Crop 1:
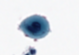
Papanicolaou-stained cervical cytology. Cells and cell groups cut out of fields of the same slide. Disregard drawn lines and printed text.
Read as parabasal cell(s).
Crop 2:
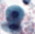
Read as squamous metaplasia.
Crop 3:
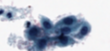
This shows squamous metaplasia.
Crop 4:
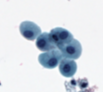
Parabasal cell(s).
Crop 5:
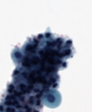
Seen here: parabasal cell(s) (category: normal cellular component).
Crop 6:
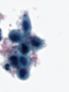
Seen here: basal cell(s) (category: normal cellular component).
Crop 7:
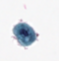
Parabasal cell(s). Category: normal cellular component.
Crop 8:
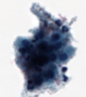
Squamous metaplasia. Category: non-neoplastic finding.